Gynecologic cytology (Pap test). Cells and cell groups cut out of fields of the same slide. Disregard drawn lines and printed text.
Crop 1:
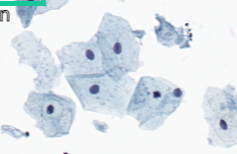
Intermediate squamous cell(s). Category: normal cellular component.
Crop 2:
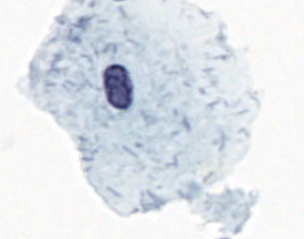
Read as intermediate squamous cell(s).
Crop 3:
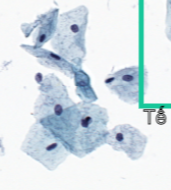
Read as intermediate squamous cell(s).
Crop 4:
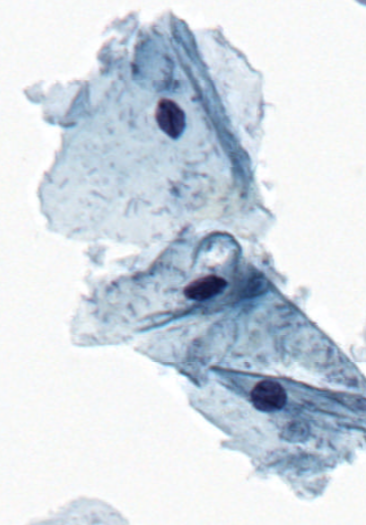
Seen here: intermediate squamous cell(s) (category: normal cellular component).